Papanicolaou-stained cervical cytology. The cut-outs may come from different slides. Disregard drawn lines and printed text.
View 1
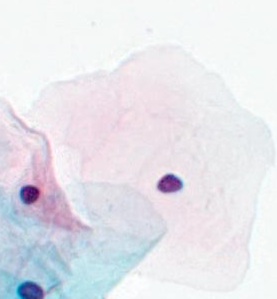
{"finding": "superficial squamous cell(s)", "category": "normal cellular component"}
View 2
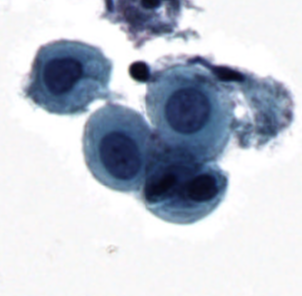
{"finding": "squamous metaplasia", "category": "non-neoplastic finding"}
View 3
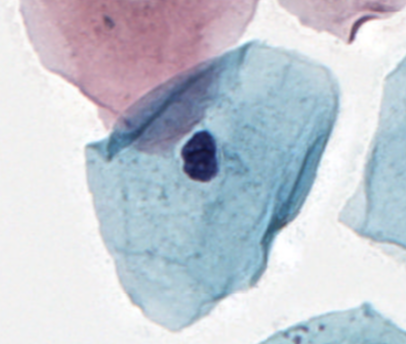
{"finding": "intermediate squamous cell(s)", "category": "normal cellular component"}
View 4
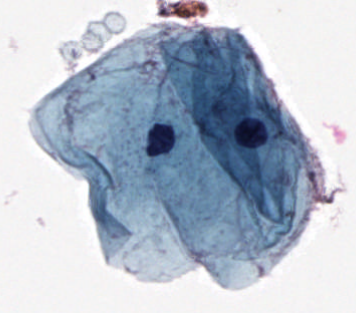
{"finding": "intermediate squamous cell(s)", "category": "normal cellular component"}
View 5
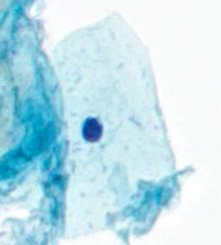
{"finding": "superficial squamous cell(s)", "category": "normal cellular component"}